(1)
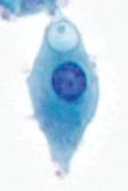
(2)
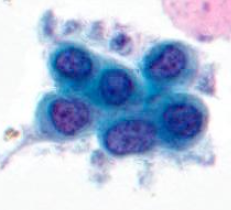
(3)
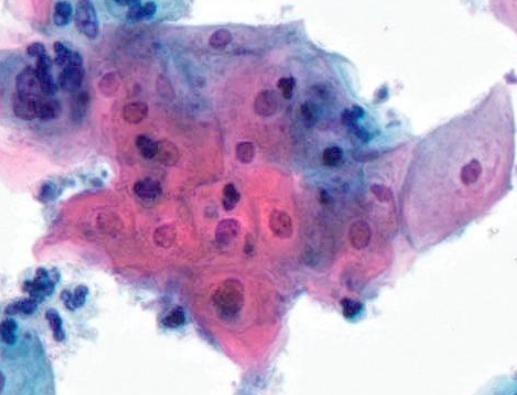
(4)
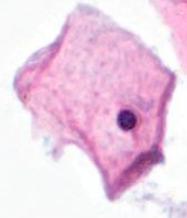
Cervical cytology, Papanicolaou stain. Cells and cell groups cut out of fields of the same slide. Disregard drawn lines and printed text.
Image 1: squamous metaplasia
Image 2: ASC-H
Image 3: keratotic change
Image 4: superficial squamous cell(s)